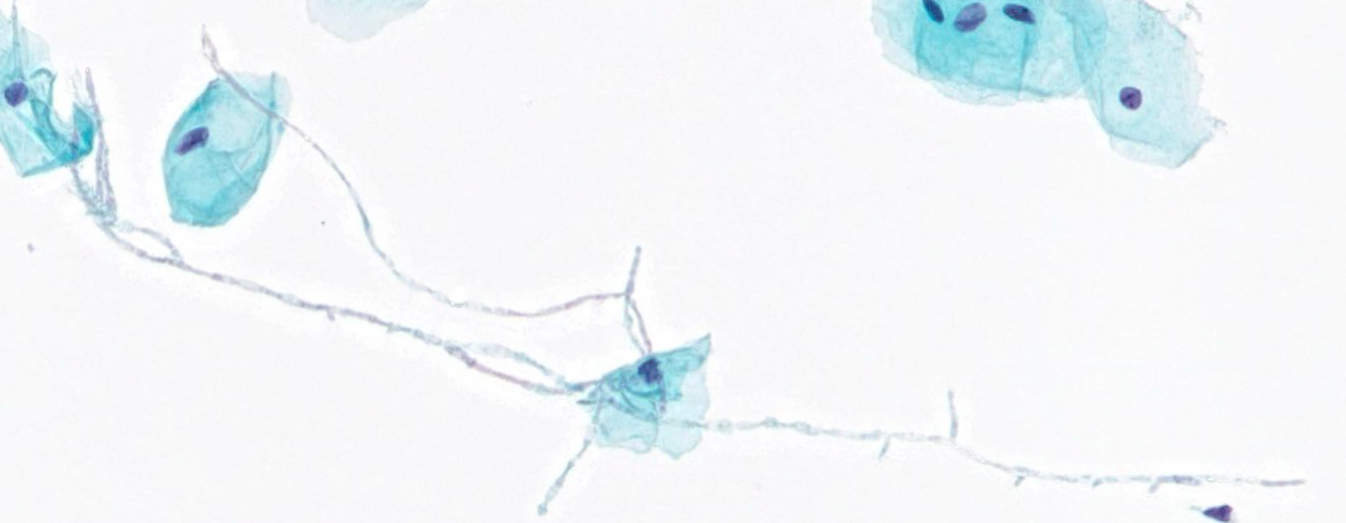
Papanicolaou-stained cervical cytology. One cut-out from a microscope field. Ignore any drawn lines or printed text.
Fungal organisms morphologically consistent with Candida spp. Category: organism.